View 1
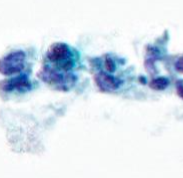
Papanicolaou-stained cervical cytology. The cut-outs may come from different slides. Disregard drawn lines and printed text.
{"finding": "neutrophil(s)"}
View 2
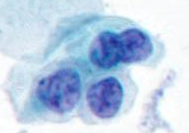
{"finding": "HSIL", "category": "epithelial cell abnormality, squamous"}
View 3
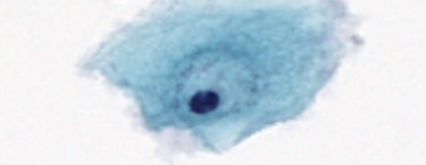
{"finding": "superficial squamous cell(s)", "category": "normal cellular component"}
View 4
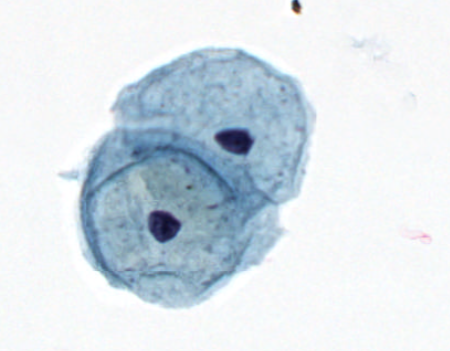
{"finding": "intermediate squamous cell(s)", "category": "normal cellular component"}
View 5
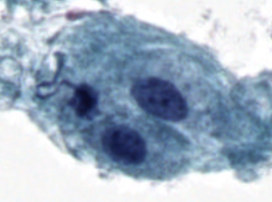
{"finding": "intermediate squamous cell(s)", "category": "normal cellular component"}
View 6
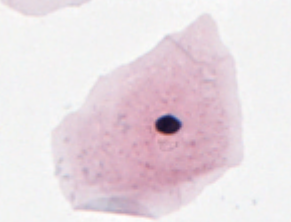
{"finding": "superficial squamous cell(s)", "category": "normal cellular component"}